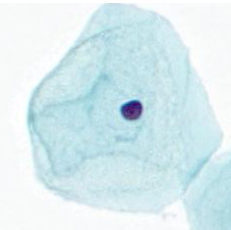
Pap test, light microscopy.
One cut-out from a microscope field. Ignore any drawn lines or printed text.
Read as superficial squamous cell(s).